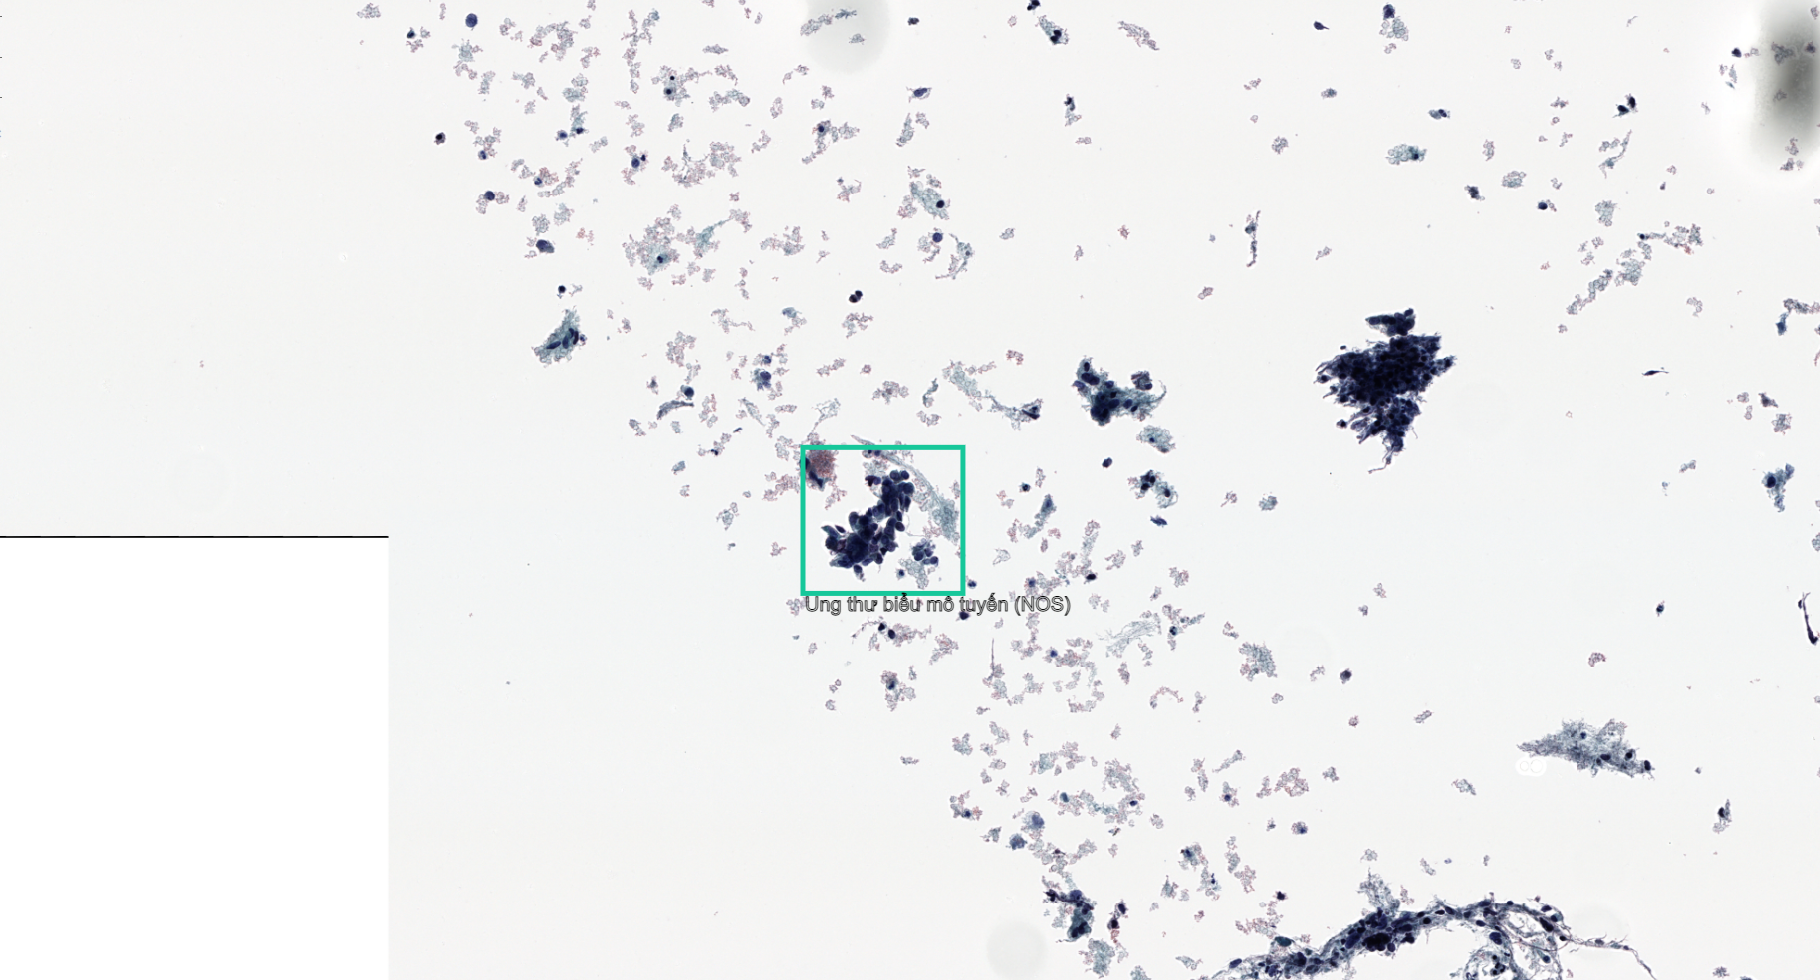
Cervical cytology, Papanicolaou stain.
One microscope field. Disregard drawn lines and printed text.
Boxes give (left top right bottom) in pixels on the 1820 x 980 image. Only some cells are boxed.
1. High-grade squamous intraepithelial lesion (HSIL): (803 447 963 593)
2. High-grade squamous intraepithelial lesion (HSIL): (1046 344 1200 469)
3. High-grade squamous intraepithelial lesion (HSIL): (1312 309 1490 458)